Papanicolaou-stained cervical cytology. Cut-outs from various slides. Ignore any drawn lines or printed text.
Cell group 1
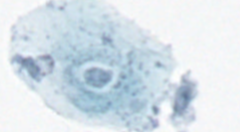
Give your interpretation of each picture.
The finding here is squamous cell(s) with a perinuclear halo.
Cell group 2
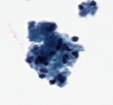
Polymorphonuclear neutrophil(s).
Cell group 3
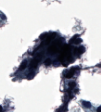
The finding here is HSIL.
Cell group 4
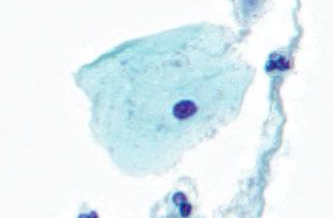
Interpretation: superficial squamous cell(s).
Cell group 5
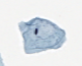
The finding here is superficial squamous cell(s).
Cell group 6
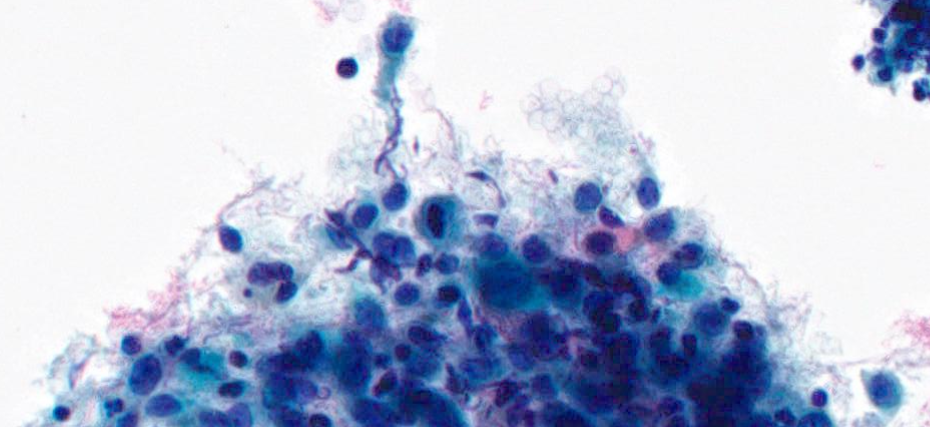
This shows HSIL.
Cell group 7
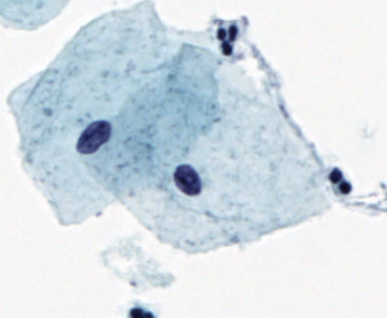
Interpretation: intermediate squamous cell(s).
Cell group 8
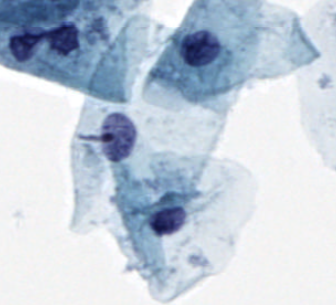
Fungal organisms morphologically consistent with Candida spp. Category: organism.